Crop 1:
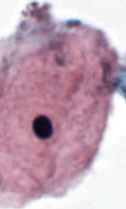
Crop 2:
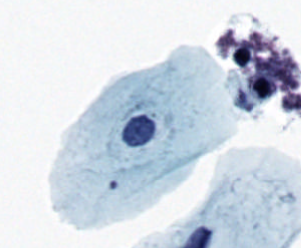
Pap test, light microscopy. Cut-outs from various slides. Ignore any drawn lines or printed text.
Crop 1: superficial squamous cell(s)
Crop 2: intermediate squamous cell(s)